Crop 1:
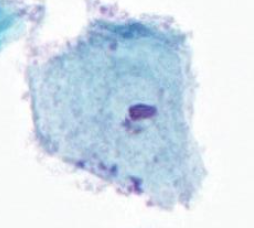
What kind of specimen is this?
Gynecologic cytology (Pap test).
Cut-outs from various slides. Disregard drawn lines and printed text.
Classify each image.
Seen here: superficial squamous cell(s) (category: normal cellular component).
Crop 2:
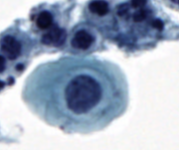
Interpretation: squamous metaplasia.
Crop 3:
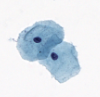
This shows intermediate squamous cell(s).
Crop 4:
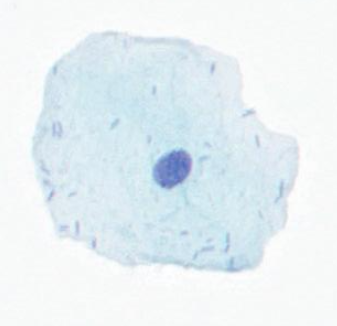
Read as intermediate squamous cell(s).